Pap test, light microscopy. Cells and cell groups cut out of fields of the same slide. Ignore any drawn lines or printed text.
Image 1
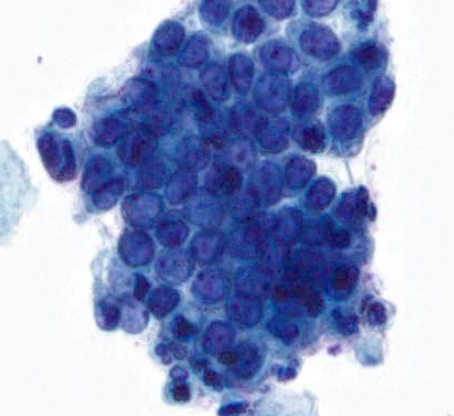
Finding: endocervical cell(s)
Category: normal cellular component
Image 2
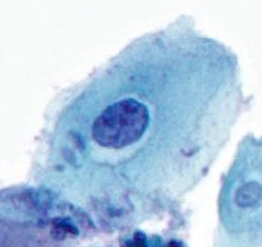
Finding: LSIL
Category: epithelial cell abnormality, squamous
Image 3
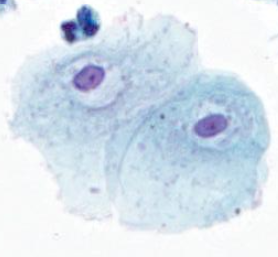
Finding: squamous cell(s) with a perinuclear halo
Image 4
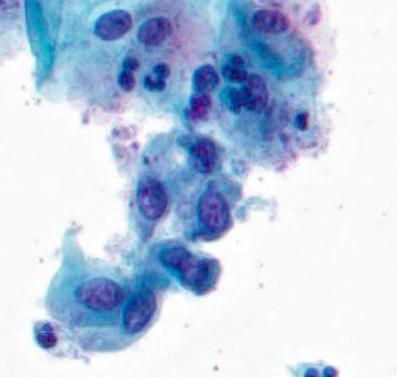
Finding: ASC-H
Category: epithelial cell abnormality, squamous
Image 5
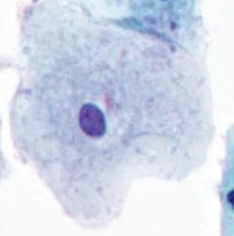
Finding: intermediate squamous cell(s)
Category: normal cellular component
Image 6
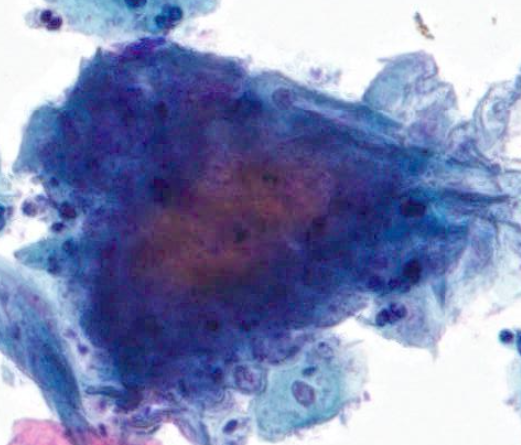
Finding: squamous cell(s) with repair
Category: non-neoplastic finding